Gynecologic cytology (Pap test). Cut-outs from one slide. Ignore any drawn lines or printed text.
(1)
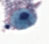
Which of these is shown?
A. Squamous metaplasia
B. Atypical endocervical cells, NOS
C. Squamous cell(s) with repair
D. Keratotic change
A. Squamous metaplasia
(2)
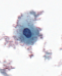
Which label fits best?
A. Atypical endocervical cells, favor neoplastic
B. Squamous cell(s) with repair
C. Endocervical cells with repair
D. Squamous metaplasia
D. Squamous metaplasia